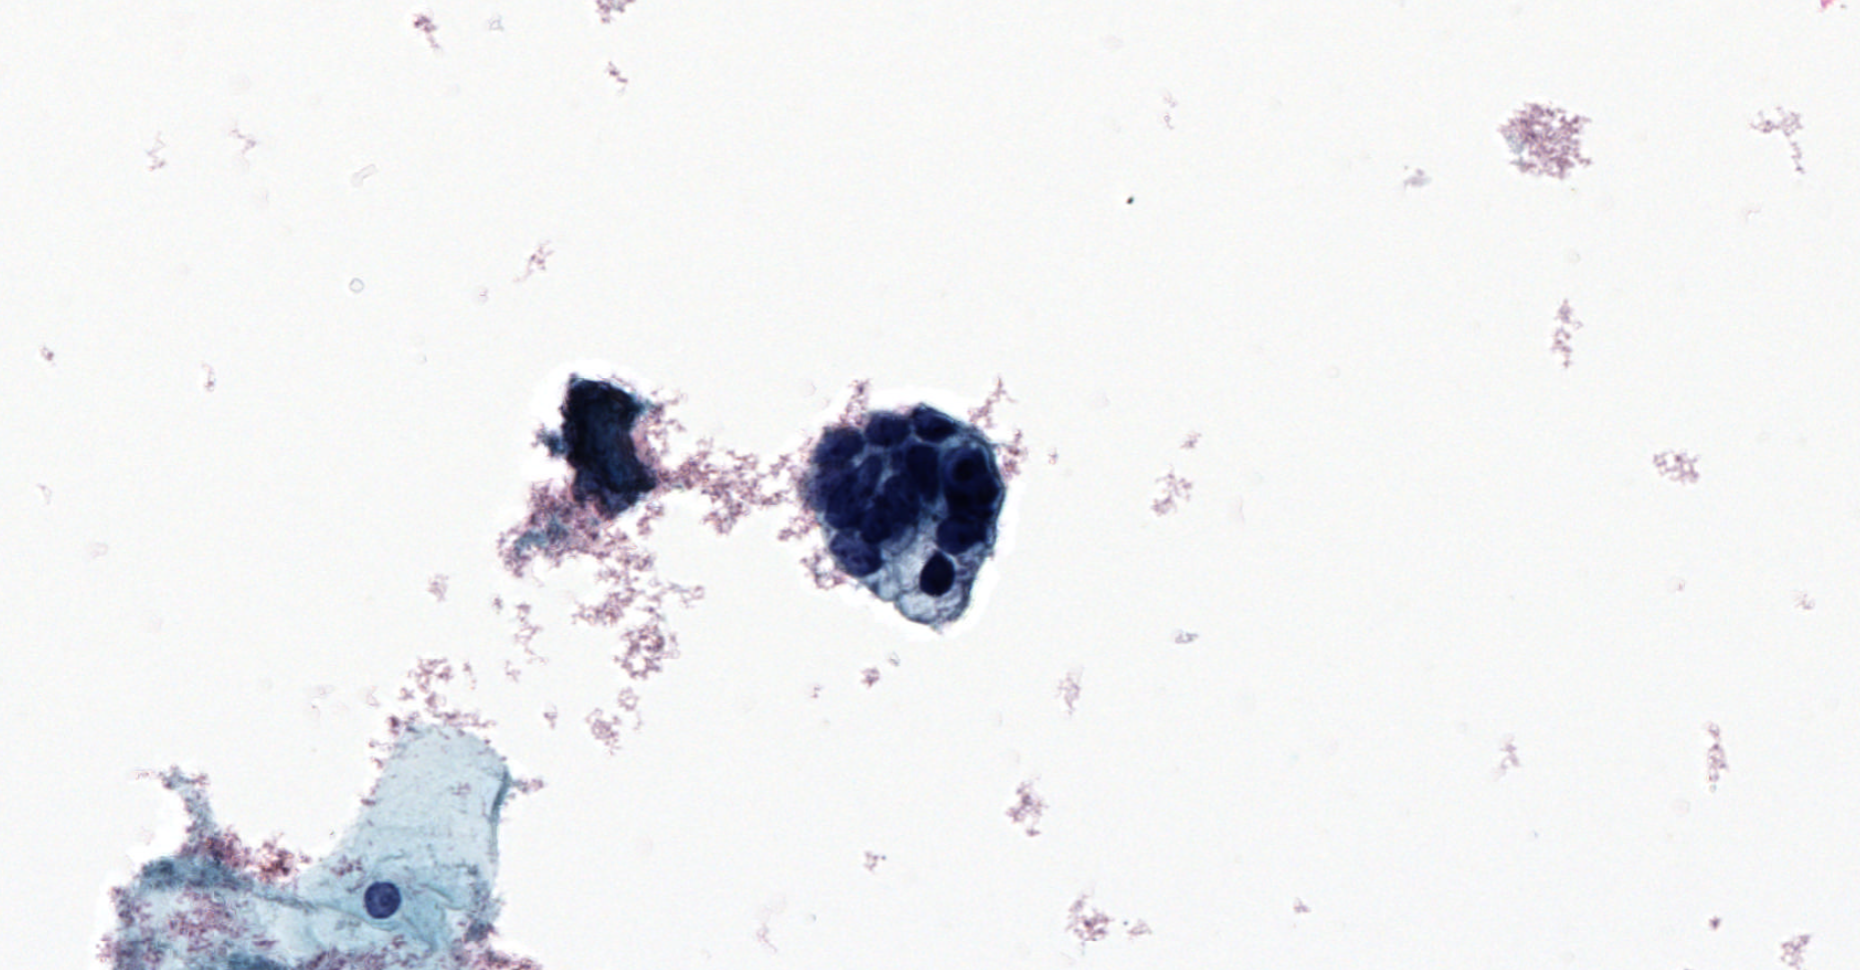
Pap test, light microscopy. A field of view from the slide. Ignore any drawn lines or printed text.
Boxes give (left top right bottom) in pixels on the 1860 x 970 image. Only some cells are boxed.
- (151 727 583 969): intermediate squamous cell(s)